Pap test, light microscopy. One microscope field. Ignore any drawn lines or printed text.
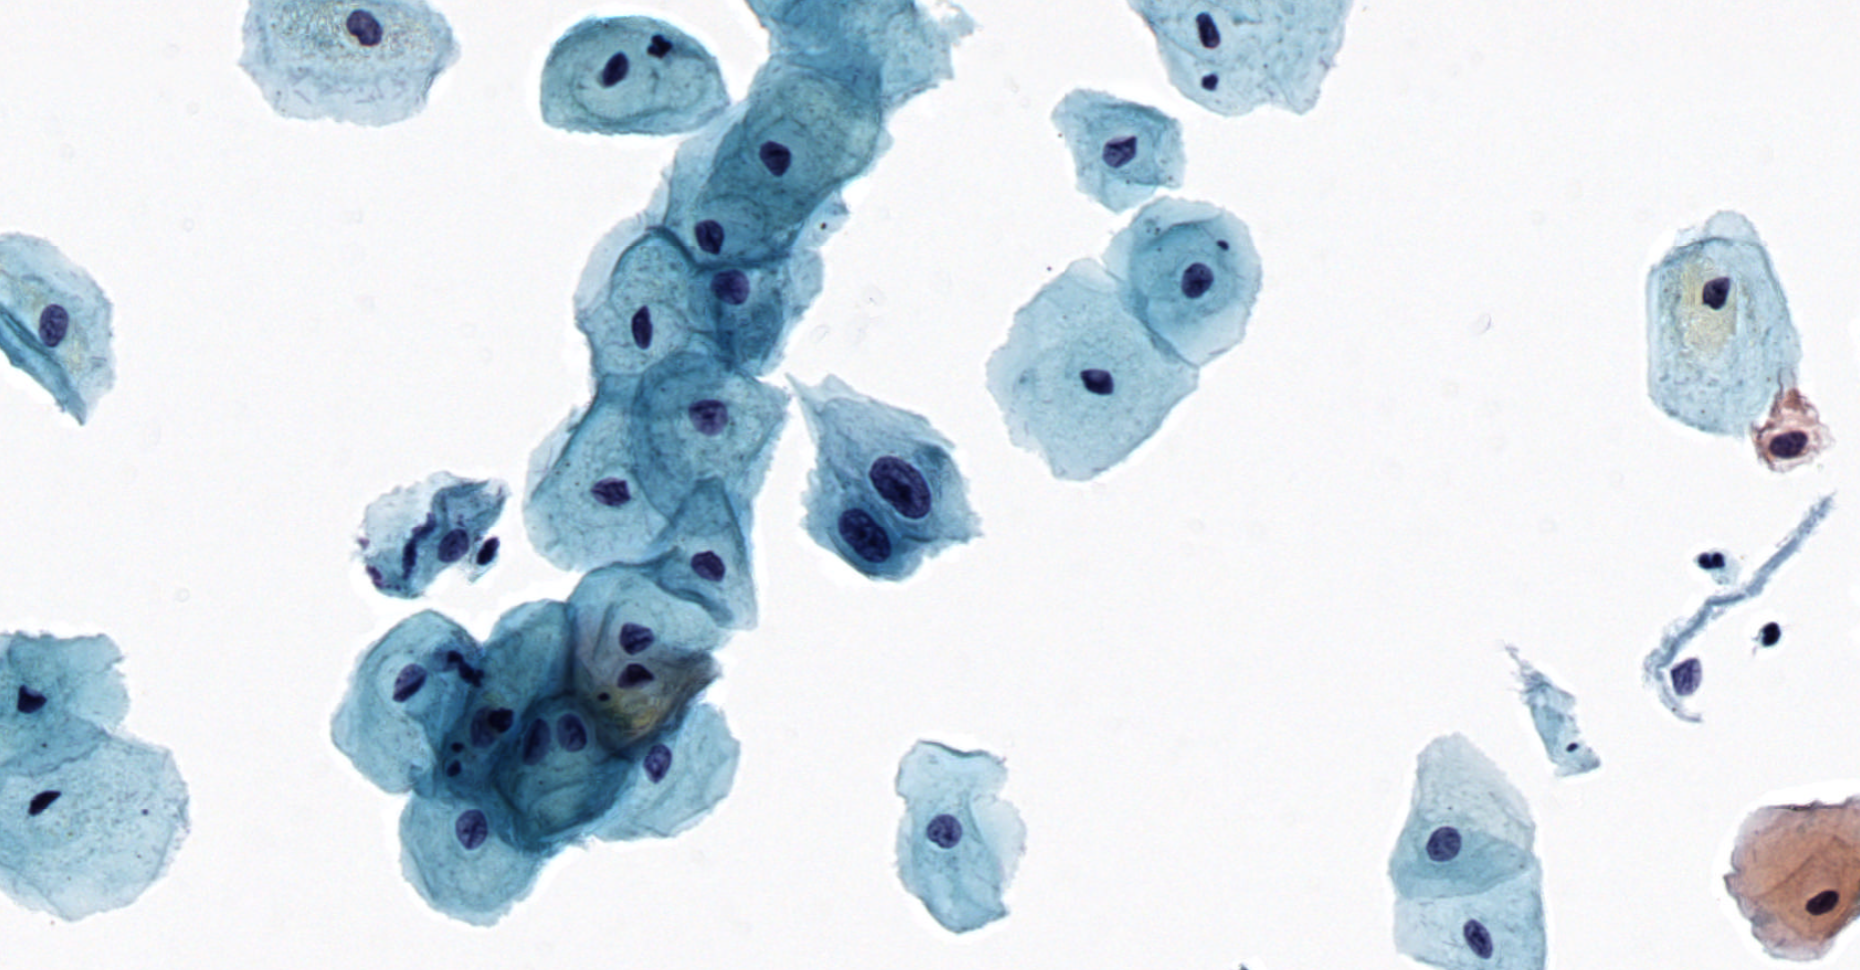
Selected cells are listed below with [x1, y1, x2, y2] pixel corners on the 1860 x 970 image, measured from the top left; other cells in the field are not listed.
1. Intermediate squamous cell(s): [240, 600, 787, 949]
2. Low-grade squamous intraepithelial lesion (LSIL): [756, 293, 1064, 639]
3. Intermediate squamous cell(s): [830, 722, 1066, 967]
4. Intermediate squamous cell(s): [1066, 171, 1335, 388]
5. Intermediate squamous cell(s): [1316, 694, 1641, 970]
6. Intermediate squamous cell(s): [1587, 171, 1860, 536]